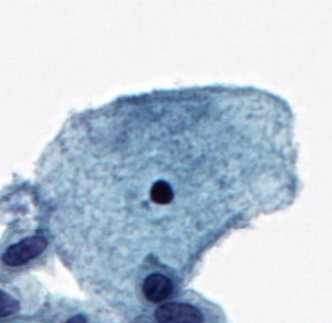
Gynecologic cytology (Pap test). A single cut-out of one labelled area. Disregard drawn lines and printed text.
{"finding": "superficial squamous cell(s)", "category": "normal cellular component"}